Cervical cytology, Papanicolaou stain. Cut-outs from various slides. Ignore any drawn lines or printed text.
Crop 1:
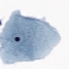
Finding: superficial squamous cell(s)
Category: normal cellular component
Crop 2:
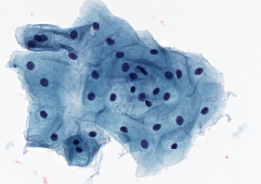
Finding: intermediate squamous cell(s)
Category: normal cellular component
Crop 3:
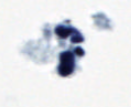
Finding: neutrophil(s)
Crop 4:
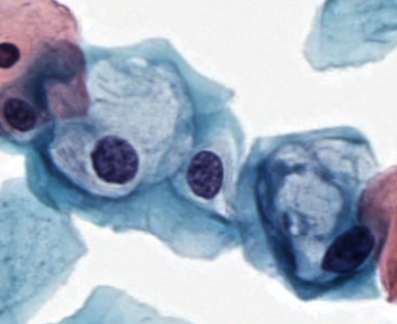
Finding: low-grade squamous intraepithelial lesion (LSIL)
Category: epithelial cell abnormality, squamous